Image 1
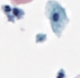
Papanicolaou-stained cervical cytology.
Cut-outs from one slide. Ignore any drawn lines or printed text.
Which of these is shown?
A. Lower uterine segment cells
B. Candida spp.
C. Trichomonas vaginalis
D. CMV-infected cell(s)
C. Trichomonas vaginalis
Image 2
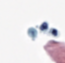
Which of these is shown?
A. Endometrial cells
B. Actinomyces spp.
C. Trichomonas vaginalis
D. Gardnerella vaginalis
C. Trichomonas vaginalis
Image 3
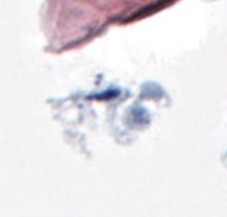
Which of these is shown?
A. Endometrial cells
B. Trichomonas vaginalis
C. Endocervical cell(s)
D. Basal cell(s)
B. Trichomonas vaginalis